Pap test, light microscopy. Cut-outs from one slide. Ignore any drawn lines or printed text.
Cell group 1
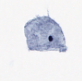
Read as shift in flora suggestive of bacterial vaginosis.
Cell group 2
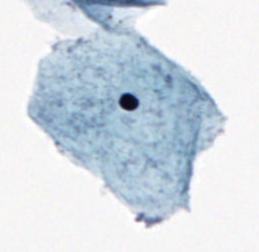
This shows superficial squamous cell(s).
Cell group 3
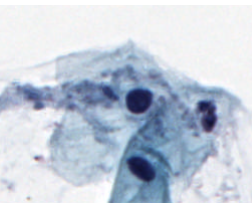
This shows intermediate squamous cell(s).
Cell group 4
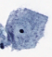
Shift in flora suggestive of bacterial vaginosis.
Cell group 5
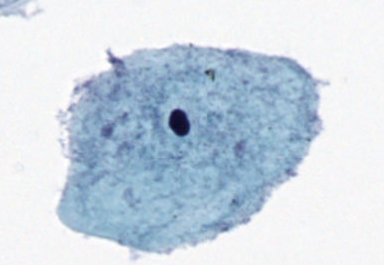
Interpretation: superficial squamous cell(s).
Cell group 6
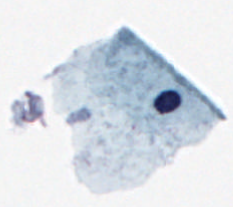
Read as intermediate squamous cell(s).